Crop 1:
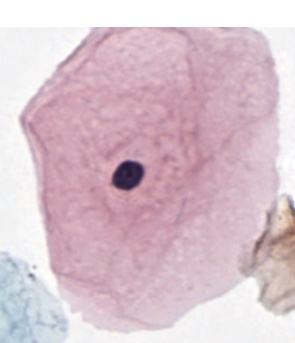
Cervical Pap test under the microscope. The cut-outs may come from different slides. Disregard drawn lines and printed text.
Superficial squamous cell(s).
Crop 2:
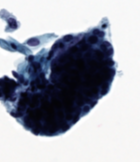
This shows ASC-H.
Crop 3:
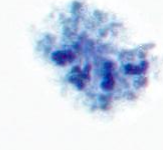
This shows neutrophil(s).
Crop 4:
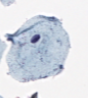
This shows intermediate squamous cell(s).
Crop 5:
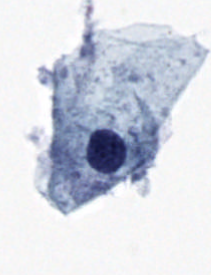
Intermediate squamous cell(s).
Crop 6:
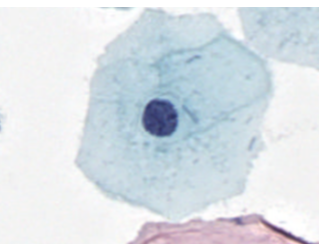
The finding here is intermediate squamous cell(s).
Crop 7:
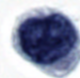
Seen here: HSIL (category: epithelial cell abnormality, squamous).
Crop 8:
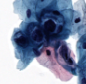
This shows low-grade squamous intraepithelial lesion (LSIL).